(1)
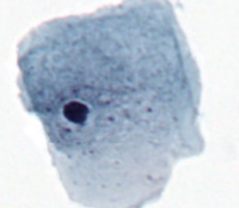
Pap test, light microscopy.
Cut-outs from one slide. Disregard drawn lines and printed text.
Superficial squamous cell(s).
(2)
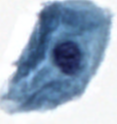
The finding here is intermediate squamous cell(s).
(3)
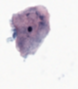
The finding here is superficial squamous cell(s).
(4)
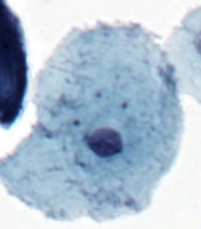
This shows intermediate squamous cell(s).